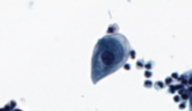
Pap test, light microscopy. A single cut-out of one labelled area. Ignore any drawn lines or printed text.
This shows squamous metaplasia.